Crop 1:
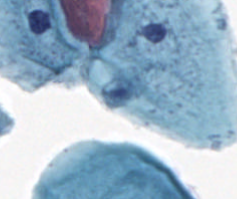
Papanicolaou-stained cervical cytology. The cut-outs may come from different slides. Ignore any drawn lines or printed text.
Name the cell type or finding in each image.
This shows Trichomonas vaginalis.
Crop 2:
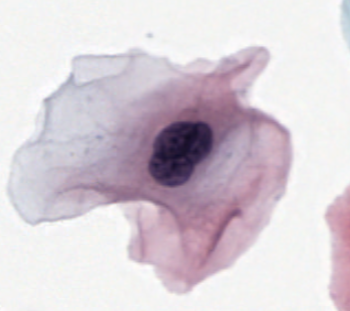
The finding here is LSIL.
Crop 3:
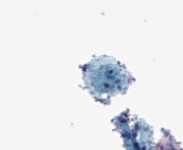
The finding here is Gardnerella vaginalis (shift in flora suggestive of bacterial vaginosis).
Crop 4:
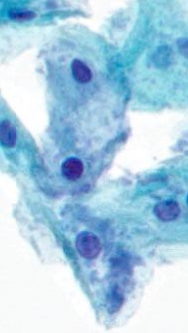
Seen here: Gardnerella vaginalis (shift in flora suggestive of bacterial vaginosis) (category: organism).
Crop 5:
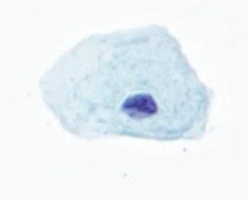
Read as intermediate squamous cell(s).